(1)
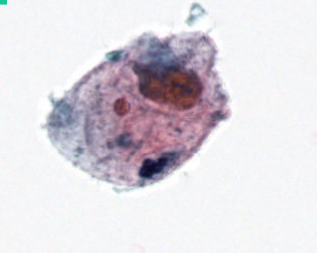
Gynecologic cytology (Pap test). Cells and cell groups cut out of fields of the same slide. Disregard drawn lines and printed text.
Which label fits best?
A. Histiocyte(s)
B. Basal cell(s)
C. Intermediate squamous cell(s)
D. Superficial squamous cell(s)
C. Intermediate squamous cell(s)
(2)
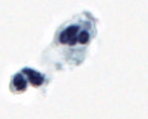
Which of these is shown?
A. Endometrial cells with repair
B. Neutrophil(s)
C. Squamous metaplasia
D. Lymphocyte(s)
B. Neutrophil(s)
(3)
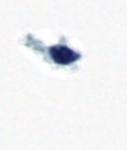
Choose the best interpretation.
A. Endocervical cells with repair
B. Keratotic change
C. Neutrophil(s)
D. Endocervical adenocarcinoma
C. Neutrophil(s)